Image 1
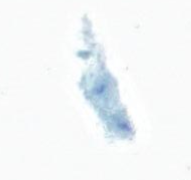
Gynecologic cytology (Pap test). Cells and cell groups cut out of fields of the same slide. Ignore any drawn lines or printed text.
{"finding": "Trichomonas vaginalis", "category": "organism"}
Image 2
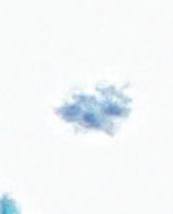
{"finding": "Trichomonas vaginalis", "category": "organism"}
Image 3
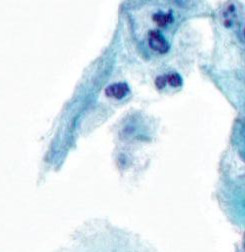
{"finding": "Trichomonas vaginalis", "category": "organism"}
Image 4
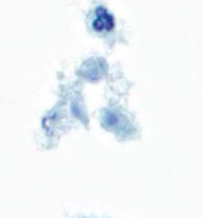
{"finding": "Trichomonas vaginalis", "category": "organism"}
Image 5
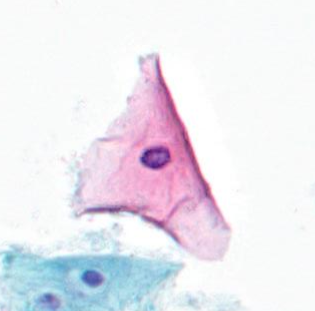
{"finding": "superficial squamous cell(s)", "category": "normal cellular component"}